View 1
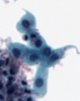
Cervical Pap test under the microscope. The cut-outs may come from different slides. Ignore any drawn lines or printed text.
This shows squamous metaplasia.
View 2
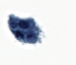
Squamous metaplasia. Category: non-neoplastic finding.
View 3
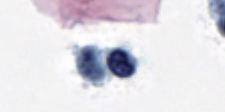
Seen here: Trichomonas vaginalis (category: organism).
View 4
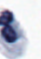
Neutrophil(s).
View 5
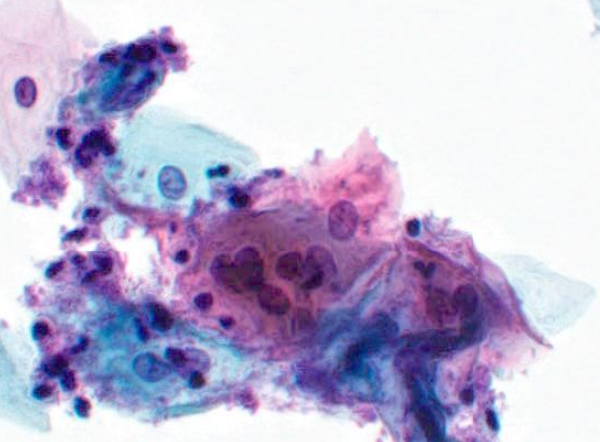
The finding here is keratotic change.
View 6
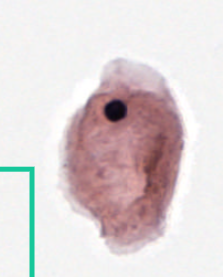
Superficial squamous cell(s).
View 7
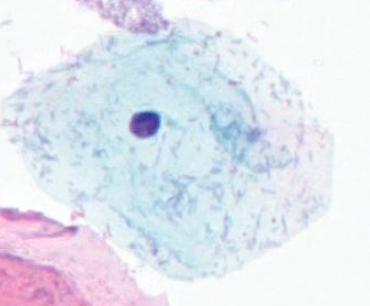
Read as superficial squamous cell(s).
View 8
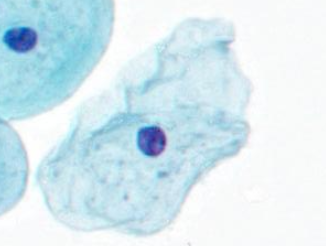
The finding here is intermediate squamous cell(s).